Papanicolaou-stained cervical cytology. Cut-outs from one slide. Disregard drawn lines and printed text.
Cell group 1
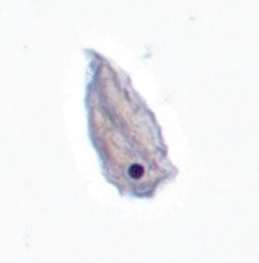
{"finding": "superficial squamous cell(s)", "category": "normal cellular component"}
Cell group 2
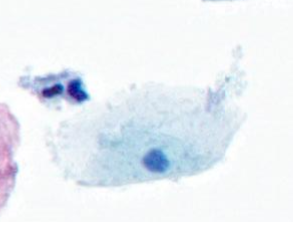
{"finding": "intermediate squamous cell(s)", "category": "normal cellular component"}